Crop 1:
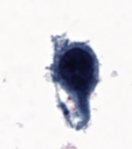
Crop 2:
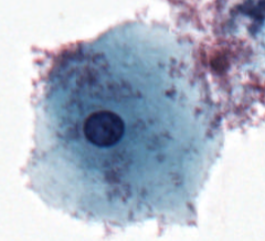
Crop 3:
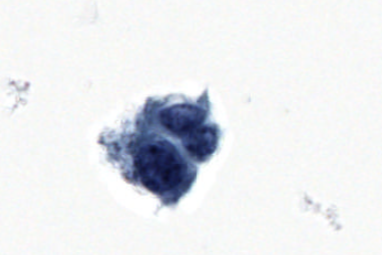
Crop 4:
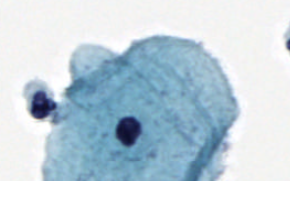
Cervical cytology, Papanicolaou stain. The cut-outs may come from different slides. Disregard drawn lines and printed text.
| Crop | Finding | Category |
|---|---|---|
| 1 | cell(s) infected with herpes simplex virus (HSV) | organism |
| 2 | intermediate squamous cell(s) | normal cellular component |
| 3 | atypical glandular cells, favor neoplastic (AGC-FN) | epithelial cell abnormality, glandular |
| 4 | superficial squamous cell(s) | normal cellular component |